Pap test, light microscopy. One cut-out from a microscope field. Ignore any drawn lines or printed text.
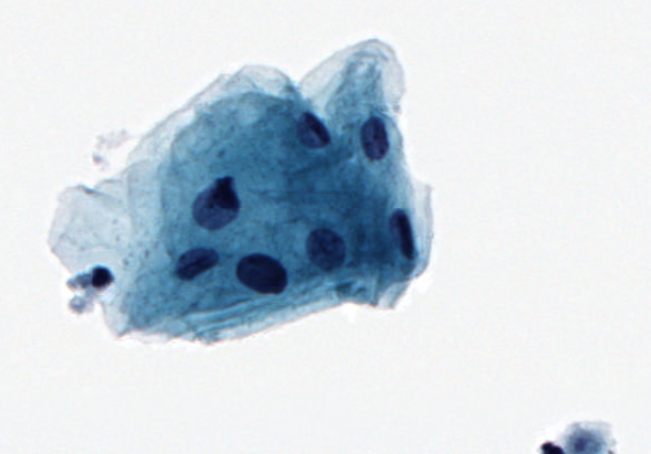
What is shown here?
Read as intermediate squamous cell(s).